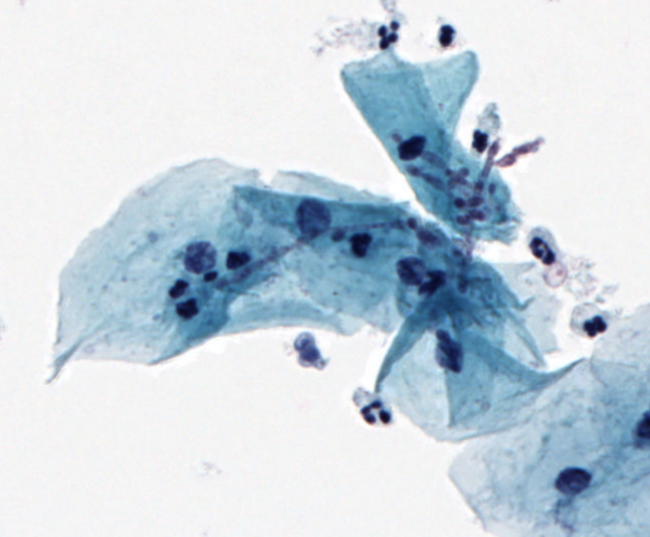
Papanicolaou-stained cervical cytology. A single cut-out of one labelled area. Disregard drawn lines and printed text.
{"finding": "Candida spp.", "category": "organism"}